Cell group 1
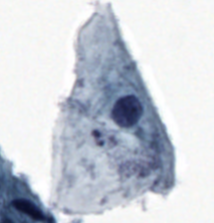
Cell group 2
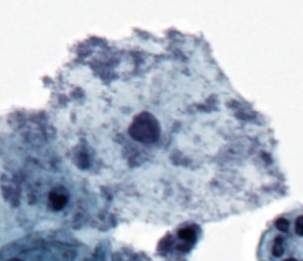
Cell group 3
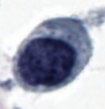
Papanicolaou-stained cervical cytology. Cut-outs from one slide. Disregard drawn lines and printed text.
Cell group 1: intermediate squamous cell(s)
Cell group 2: Gardnerella vaginalis
Cell group 3: high-grade squamous intraepithelial lesion (HSIL)